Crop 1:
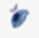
Cervical cytology, Papanicolaou stain.
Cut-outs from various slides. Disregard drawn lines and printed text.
Finding: squamous metaplasia
Category: non-neoplastic finding
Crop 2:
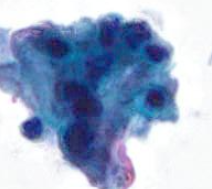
Finding: low-grade squamous intraepithelial lesion (LSIL)
Category: epithelial cell abnormality, squamous